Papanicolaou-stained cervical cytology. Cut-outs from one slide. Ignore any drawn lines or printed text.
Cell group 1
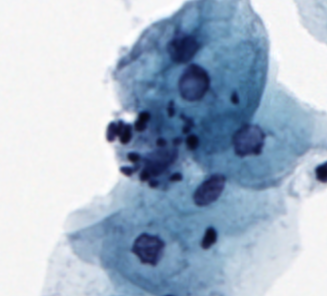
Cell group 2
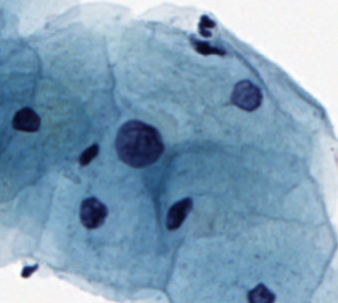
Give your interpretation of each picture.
Cell group 1: intermediate squamous cell(s)
Cell group 2: intermediate squamous cell(s)